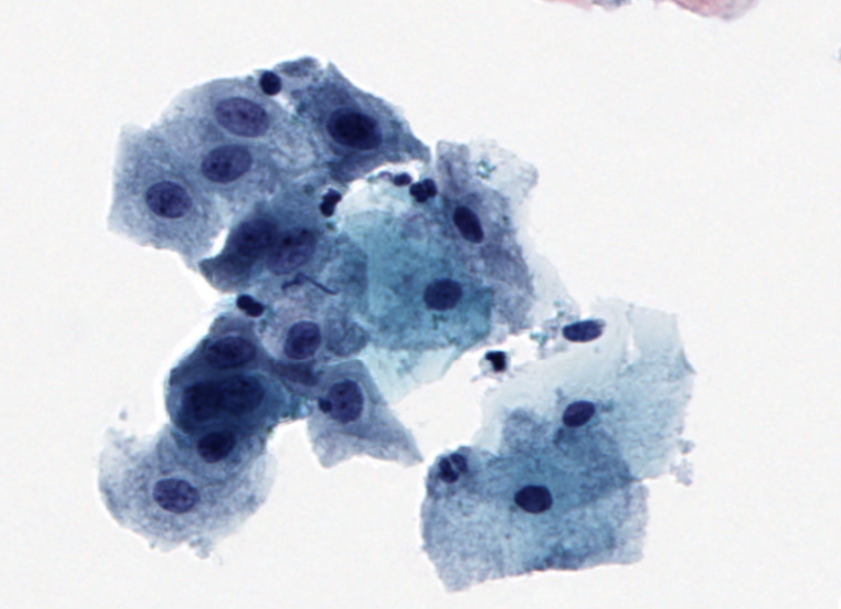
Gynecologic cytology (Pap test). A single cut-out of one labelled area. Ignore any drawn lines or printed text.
Read as shift in flora suggestive of bacterial vaginosis.